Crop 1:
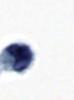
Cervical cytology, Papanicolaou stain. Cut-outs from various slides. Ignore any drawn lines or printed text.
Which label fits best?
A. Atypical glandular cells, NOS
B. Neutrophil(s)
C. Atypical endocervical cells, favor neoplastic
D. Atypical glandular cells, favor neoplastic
B. Neutrophil(s)
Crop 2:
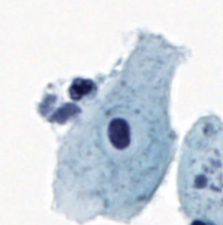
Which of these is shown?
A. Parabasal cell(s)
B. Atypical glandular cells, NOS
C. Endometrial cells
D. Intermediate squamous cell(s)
D. Intermediate squamous cell(s)
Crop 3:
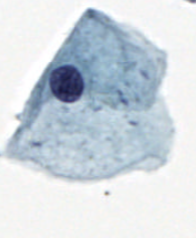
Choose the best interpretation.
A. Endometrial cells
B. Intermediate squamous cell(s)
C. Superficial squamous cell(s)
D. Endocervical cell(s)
B. Intermediate squamous cell(s)